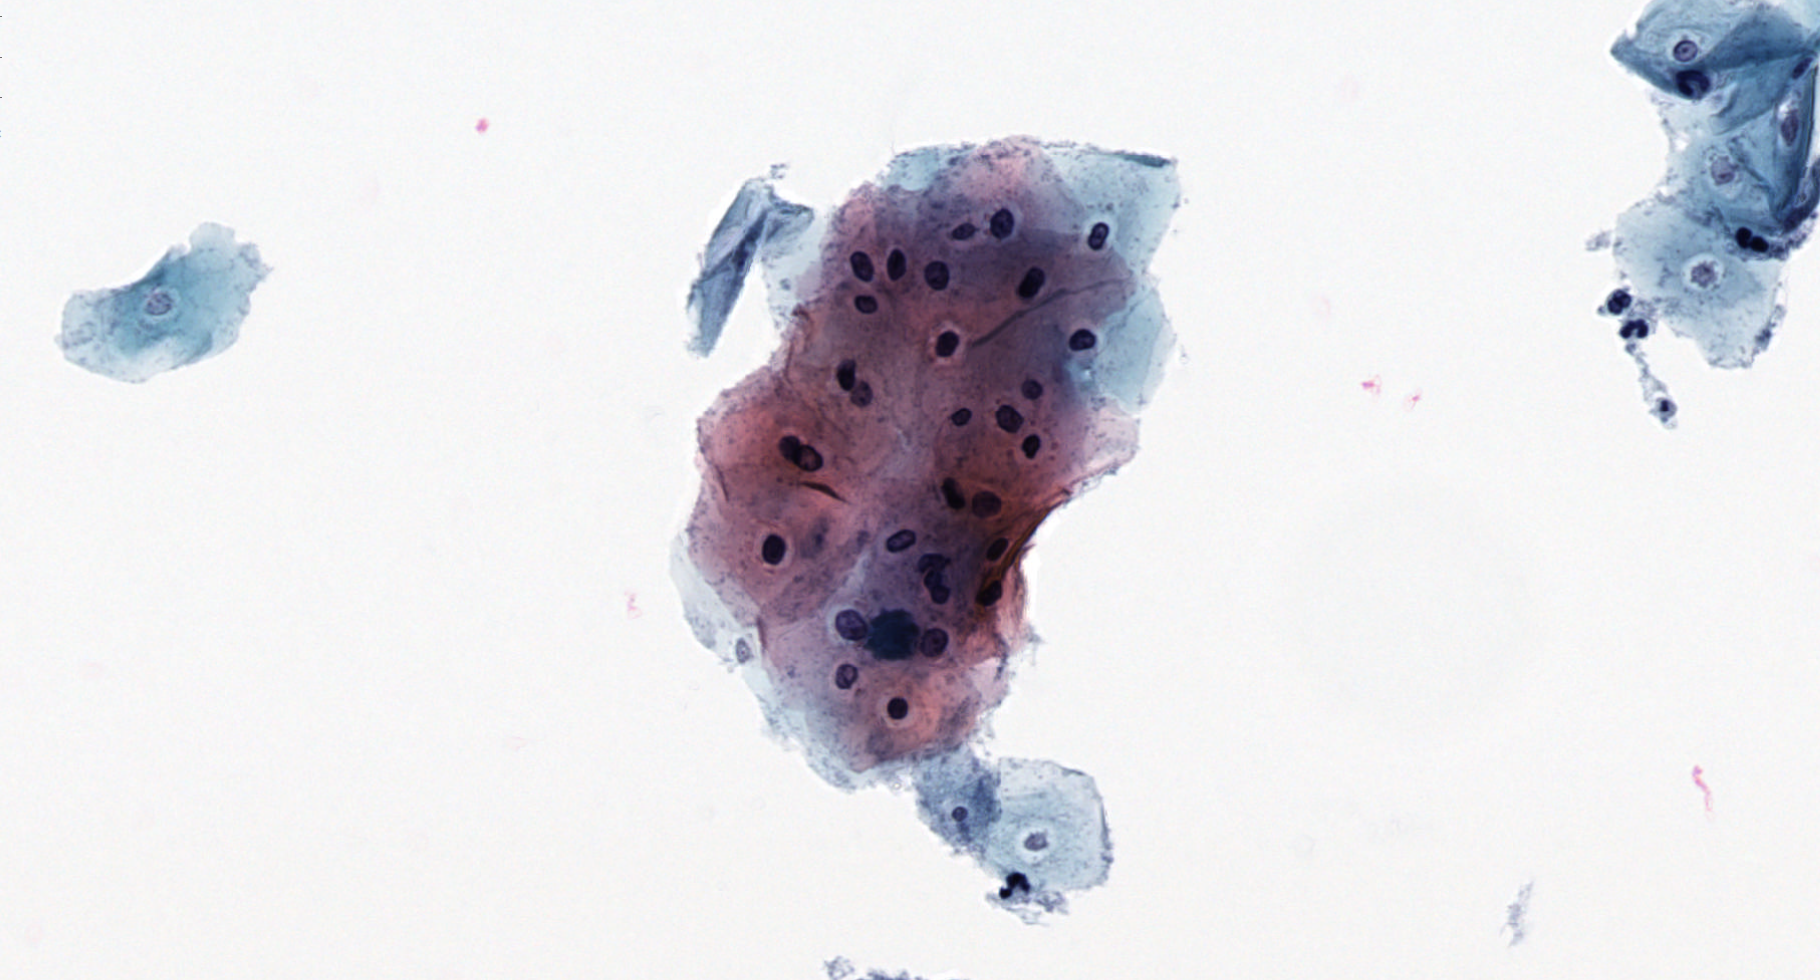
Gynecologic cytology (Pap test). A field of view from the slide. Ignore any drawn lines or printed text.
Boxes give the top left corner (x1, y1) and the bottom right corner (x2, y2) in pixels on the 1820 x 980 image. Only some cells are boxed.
Squamous cell(s) with a perinuclear halo at x1=17, y1=167, x2=321, y2=450
Squamous cell(s) with a perinuclear halo at x1=892, y1=716, x2=1199, y2=960